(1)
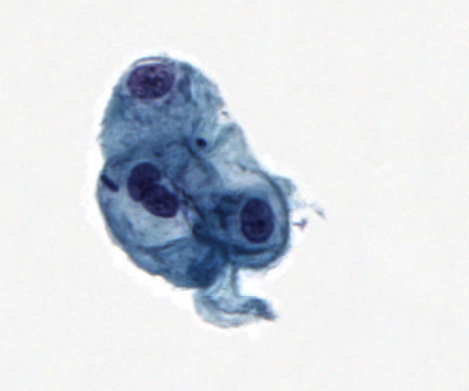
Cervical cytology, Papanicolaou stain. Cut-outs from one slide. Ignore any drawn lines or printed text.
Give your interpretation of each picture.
Seen here: LSIL (category: epithelial cell abnormality, squamous).
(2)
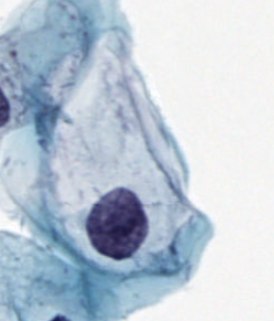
LSIL. Category: epithelial cell abnormality, squamous.
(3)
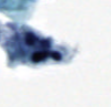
This shows polymorphonuclear neutrophil(s).
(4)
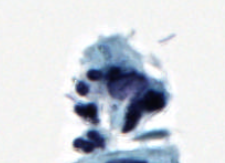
Interpretation: polymorphonuclear neutrophil(s).
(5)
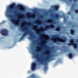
Read as polymorphonuclear neutrophil(s).